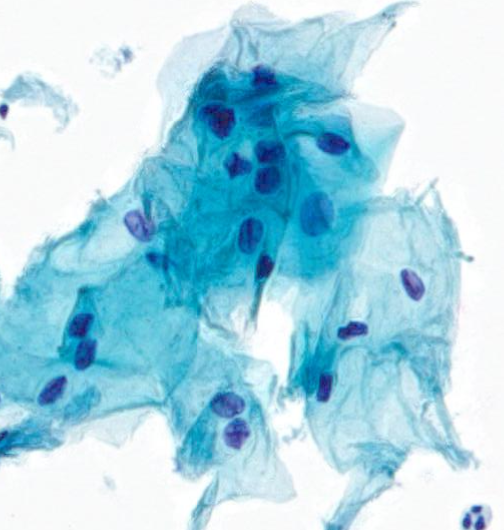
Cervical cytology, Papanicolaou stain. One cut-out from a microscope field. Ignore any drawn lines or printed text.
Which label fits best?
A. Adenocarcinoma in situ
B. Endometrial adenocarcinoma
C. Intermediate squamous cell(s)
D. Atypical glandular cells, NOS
C. Intermediate squamous cell(s)